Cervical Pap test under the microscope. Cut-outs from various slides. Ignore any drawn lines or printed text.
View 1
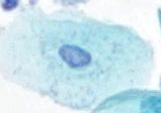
Finding: intermediate squamous cell(s)
Category: normal cellular component
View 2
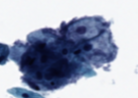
Finding: Gardnerella vaginalis
Category: organism
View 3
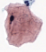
Finding: superficial squamous cell(s)
Category: normal cellular component
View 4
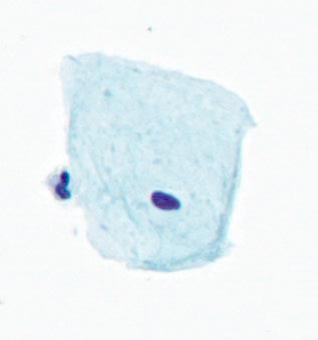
Finding: superficial squamous cell(s)
Category: normal cellular component
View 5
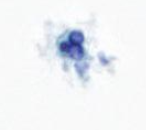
Finding: neutrophil(s)